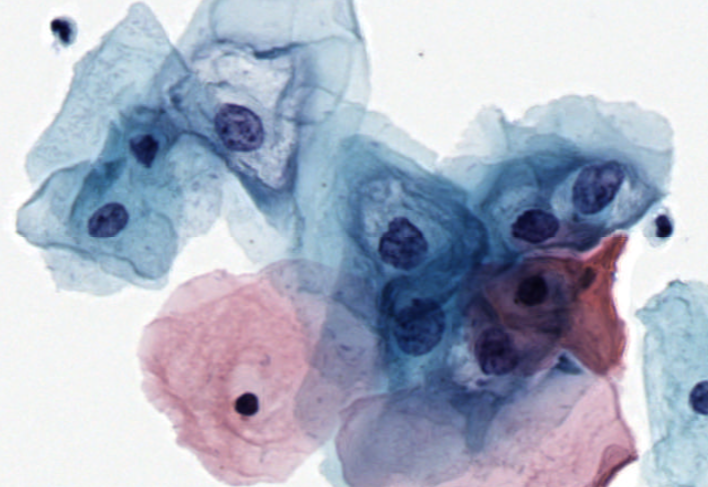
Pap test, light microscopy.
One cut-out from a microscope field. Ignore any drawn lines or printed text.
Interpretation: LSIL.